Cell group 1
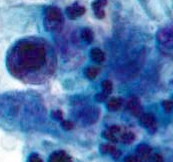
Cervical cytology, Papanicolaou stain.
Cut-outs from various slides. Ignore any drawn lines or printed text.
{"finding": "HSIL", "category": "epithelial cell abnormality, squamous"}
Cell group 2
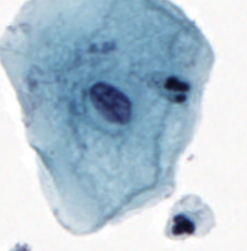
{"finding": "intermediate squamous cell(s)", "category": "normal cellular component"}
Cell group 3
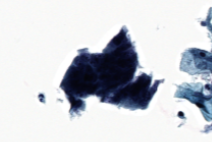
{"finding": "atypical glandular cells, favor neoplastic", "category": "epithelial cell abnormality, glandular"}